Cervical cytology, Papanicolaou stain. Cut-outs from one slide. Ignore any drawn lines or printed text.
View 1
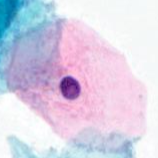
Superficial squamous cell(s). Category: normal cellular component.
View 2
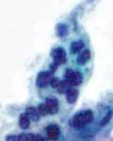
The finding here is polymorphonuclear neutrophil(s).
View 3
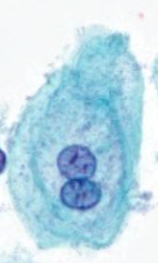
Read as atypical squamous cells of undetermined significance (ASC-US).
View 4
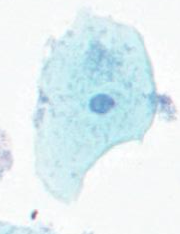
This shows intermediate squamous cell(s).
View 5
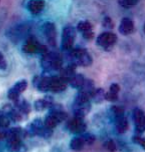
This shows polymorphonuclear neutrophil(s).
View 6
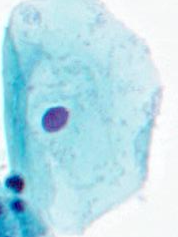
Intermediate squamous cell(s). Category: normal cellular component.
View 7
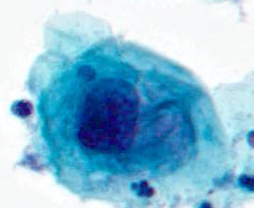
Read as LSIL.
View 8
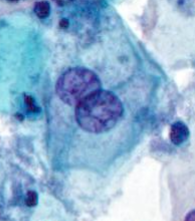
The finding here is atypical squamous cells of undetermined significance (ASC-US).